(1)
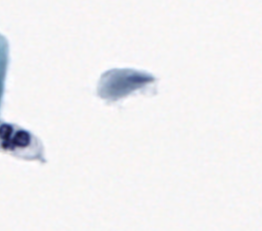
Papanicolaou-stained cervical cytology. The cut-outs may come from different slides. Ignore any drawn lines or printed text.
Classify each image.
Trichomonas vaginalis.
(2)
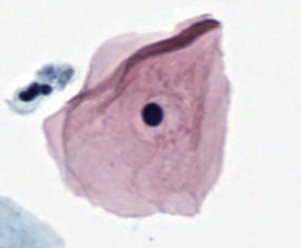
Superficial squamous cell(s).
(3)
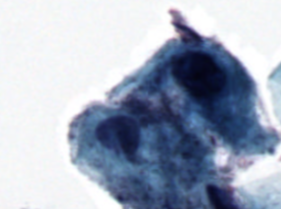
Seen here: atypical squamous cells of undetermined significance (ASC-US) (category: epithelial cell abnormality, squamous).
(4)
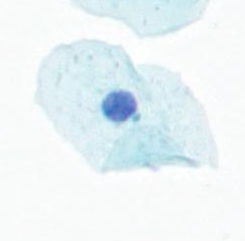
Intermediate squamous cell(s).
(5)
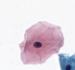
Seen here: superficial squamous cell(s) (category: normal cellular component).